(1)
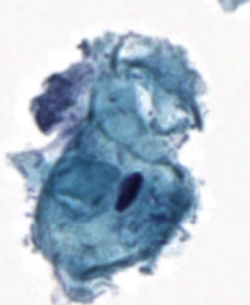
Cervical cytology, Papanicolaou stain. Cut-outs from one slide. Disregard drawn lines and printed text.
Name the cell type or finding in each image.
Read as superficial squamous cell(s).
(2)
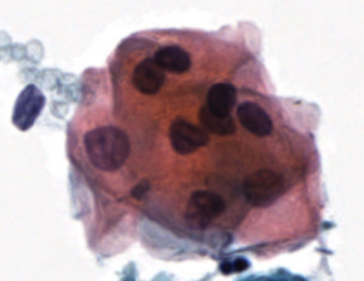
Interpretation: atypical squamous cells of undetermined significance (ASC-US).